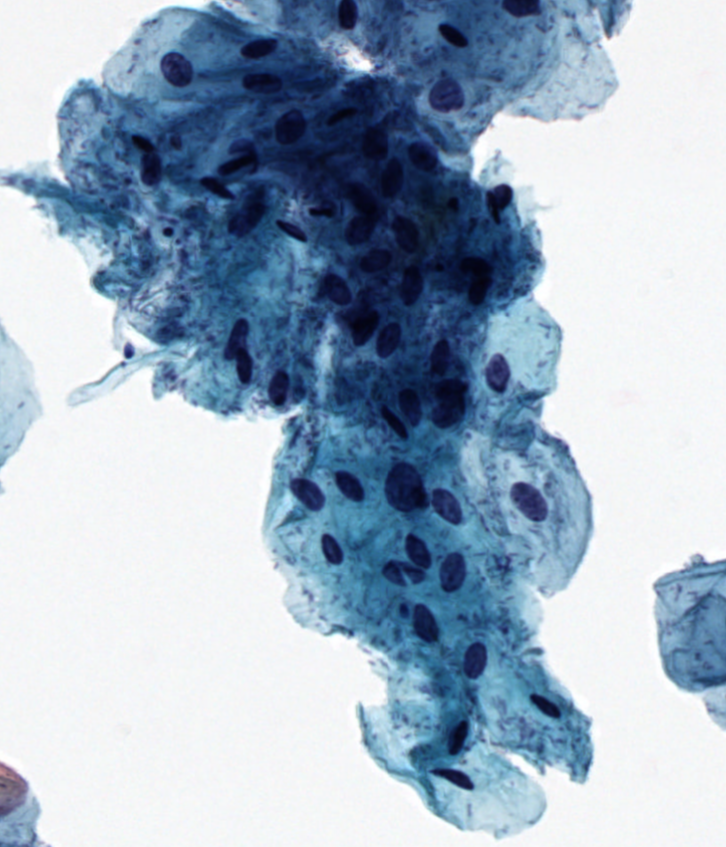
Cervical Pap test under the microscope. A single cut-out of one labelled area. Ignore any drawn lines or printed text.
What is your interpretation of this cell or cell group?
The finding here is intermediate squamous cell(s).